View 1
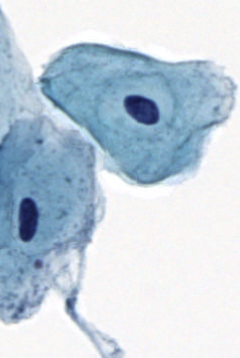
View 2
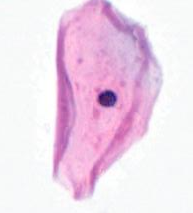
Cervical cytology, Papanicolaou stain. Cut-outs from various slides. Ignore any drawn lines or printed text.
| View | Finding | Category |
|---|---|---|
| 1 | intermediate squamous cell(s) | normal cellular component |
| 2 | superficial squamous cell(s) | normal cellular component |